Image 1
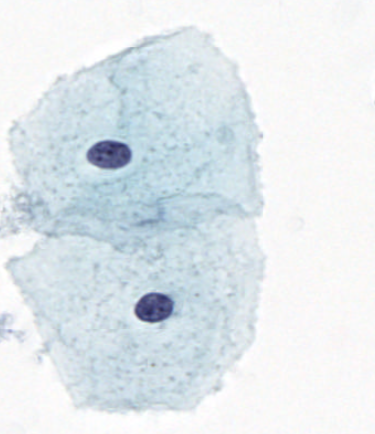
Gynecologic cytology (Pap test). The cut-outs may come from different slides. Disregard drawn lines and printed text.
Intermediate squamous cell(s).
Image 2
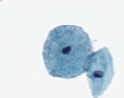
This shows squamous metaplasia.
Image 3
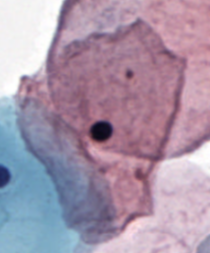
Interpretation: superficial squamous cell(s).
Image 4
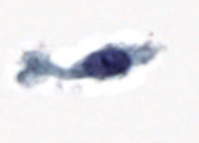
Interpretation: endocervical glandular cell(s).
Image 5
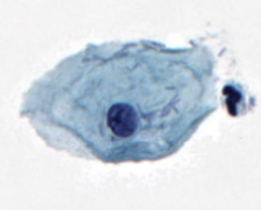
Read as intermediate squamous cell(s).
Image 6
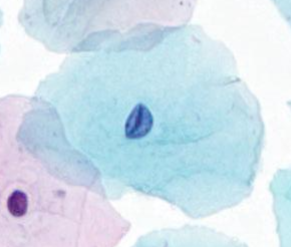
Read as intermediate squamous cell(s).
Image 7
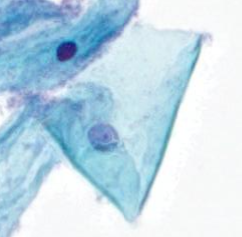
This shows intermediate squamous cell(s).
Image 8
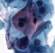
Interpretation: LSIL.